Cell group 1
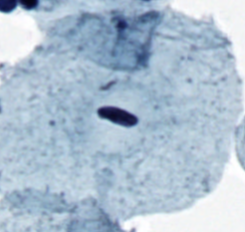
Pap test, light microscopy.
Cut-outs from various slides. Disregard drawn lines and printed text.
This shows superficial squamous cell(s).
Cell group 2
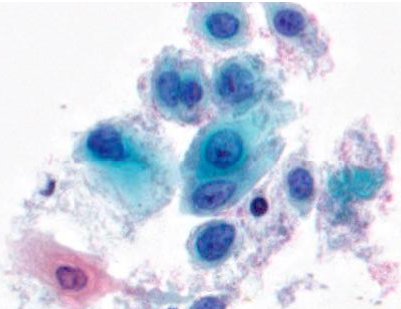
Seen here: high-grade squamous intraepithelial lesion (HSIL) (category: epithelial cell abnormality, squamous).
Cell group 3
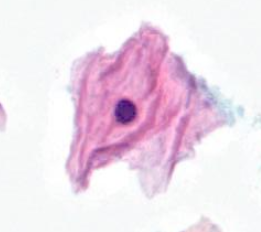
Read as superficial squamous cell(s).
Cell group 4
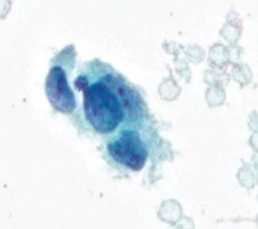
High-grade squamous intraepithelial lesion (HSIL).